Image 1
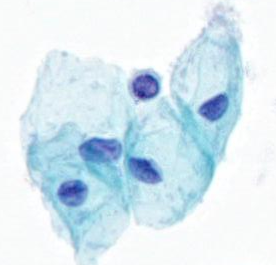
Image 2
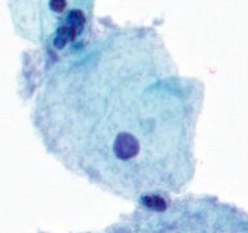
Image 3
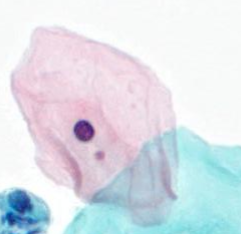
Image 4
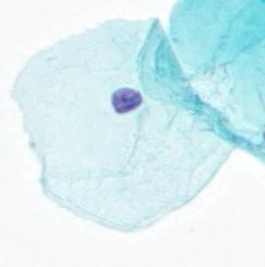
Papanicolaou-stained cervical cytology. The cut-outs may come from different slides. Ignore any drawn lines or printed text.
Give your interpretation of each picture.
Image 1: intermediate squamous cell(s)
Image 2: Gardnerella vaginalis (shift in flora suggestive of bacterial vaginosis)
Image 3: superficial squamous cell(s)
Image 4: intermediate squamous cell(s)